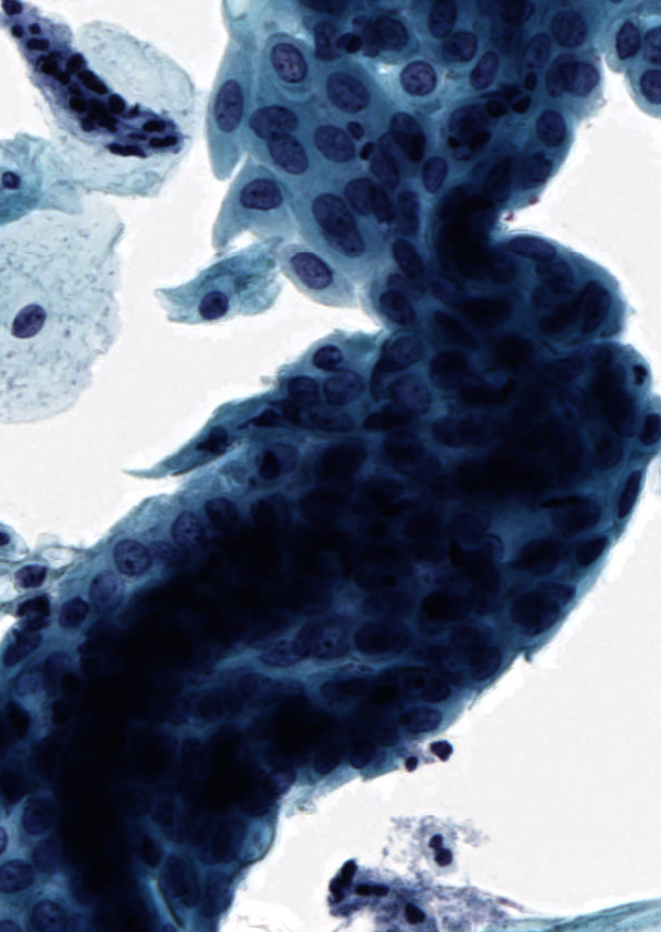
Pap test, light microscopy.
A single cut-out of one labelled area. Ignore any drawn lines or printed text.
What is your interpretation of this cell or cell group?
Seen here: squamous metaplasia (category: non-neoplastic finding).